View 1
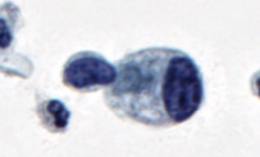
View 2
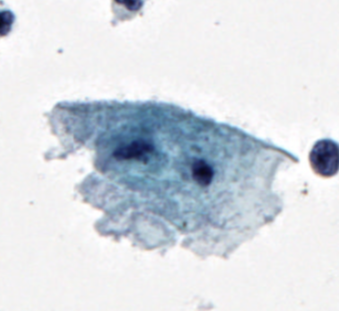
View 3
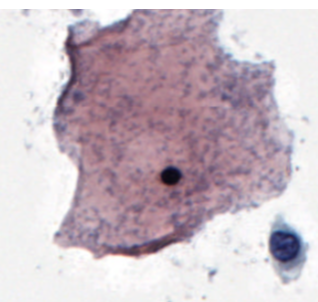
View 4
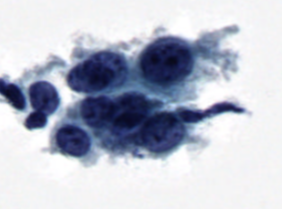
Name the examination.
Papanicolaou-stained cervical cytology.
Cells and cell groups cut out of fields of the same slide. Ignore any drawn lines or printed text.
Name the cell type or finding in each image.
View 1: atypical squamous cells, cannot exclude HSIL (ASC-H)
View 2: Gardnerella vaginalis (shift in flora suggestive of bacterial vaginosis)
View 3: superficial squamous cell(s)
View 4: high-grade squamous intraepithelial lesion (HSIL)